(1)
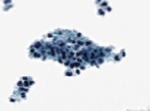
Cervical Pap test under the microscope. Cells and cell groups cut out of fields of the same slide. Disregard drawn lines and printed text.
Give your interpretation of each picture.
Neutrophil(s).
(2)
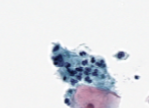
Interpretation: neutrophil(s).
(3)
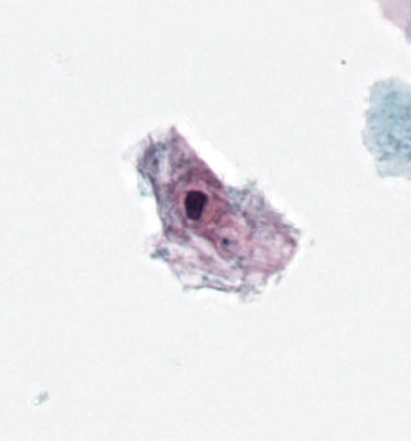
Read as superficial squamous cell(s).
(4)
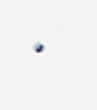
The finding here is neutrophil(s).
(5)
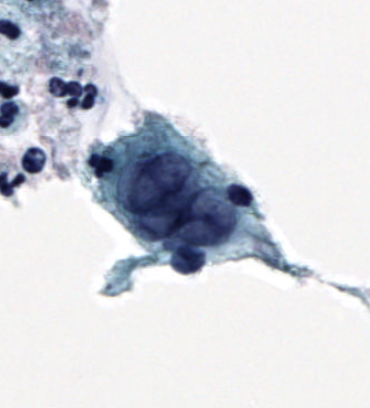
This shows cell(s) infected with herpes simplex virus (HSV).
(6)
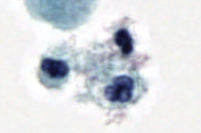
Interpretation: neutrophil(s).